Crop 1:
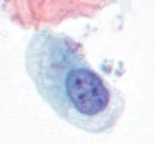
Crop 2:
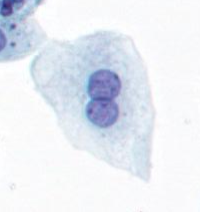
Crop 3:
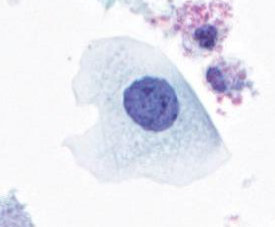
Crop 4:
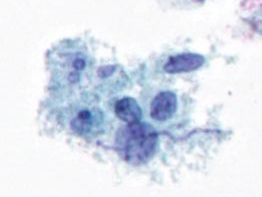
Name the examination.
Gynecologic cytology (Pap test).
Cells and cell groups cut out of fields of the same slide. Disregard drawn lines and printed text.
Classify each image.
Crop 1: atypical squamous cells, cannot exclude HSIL (ASC-H)
Crop 2: ASC-US
Crop 3: LSIL
Crop 4: atypical squamous cells, cannot exclude HSIL (ASC-H)